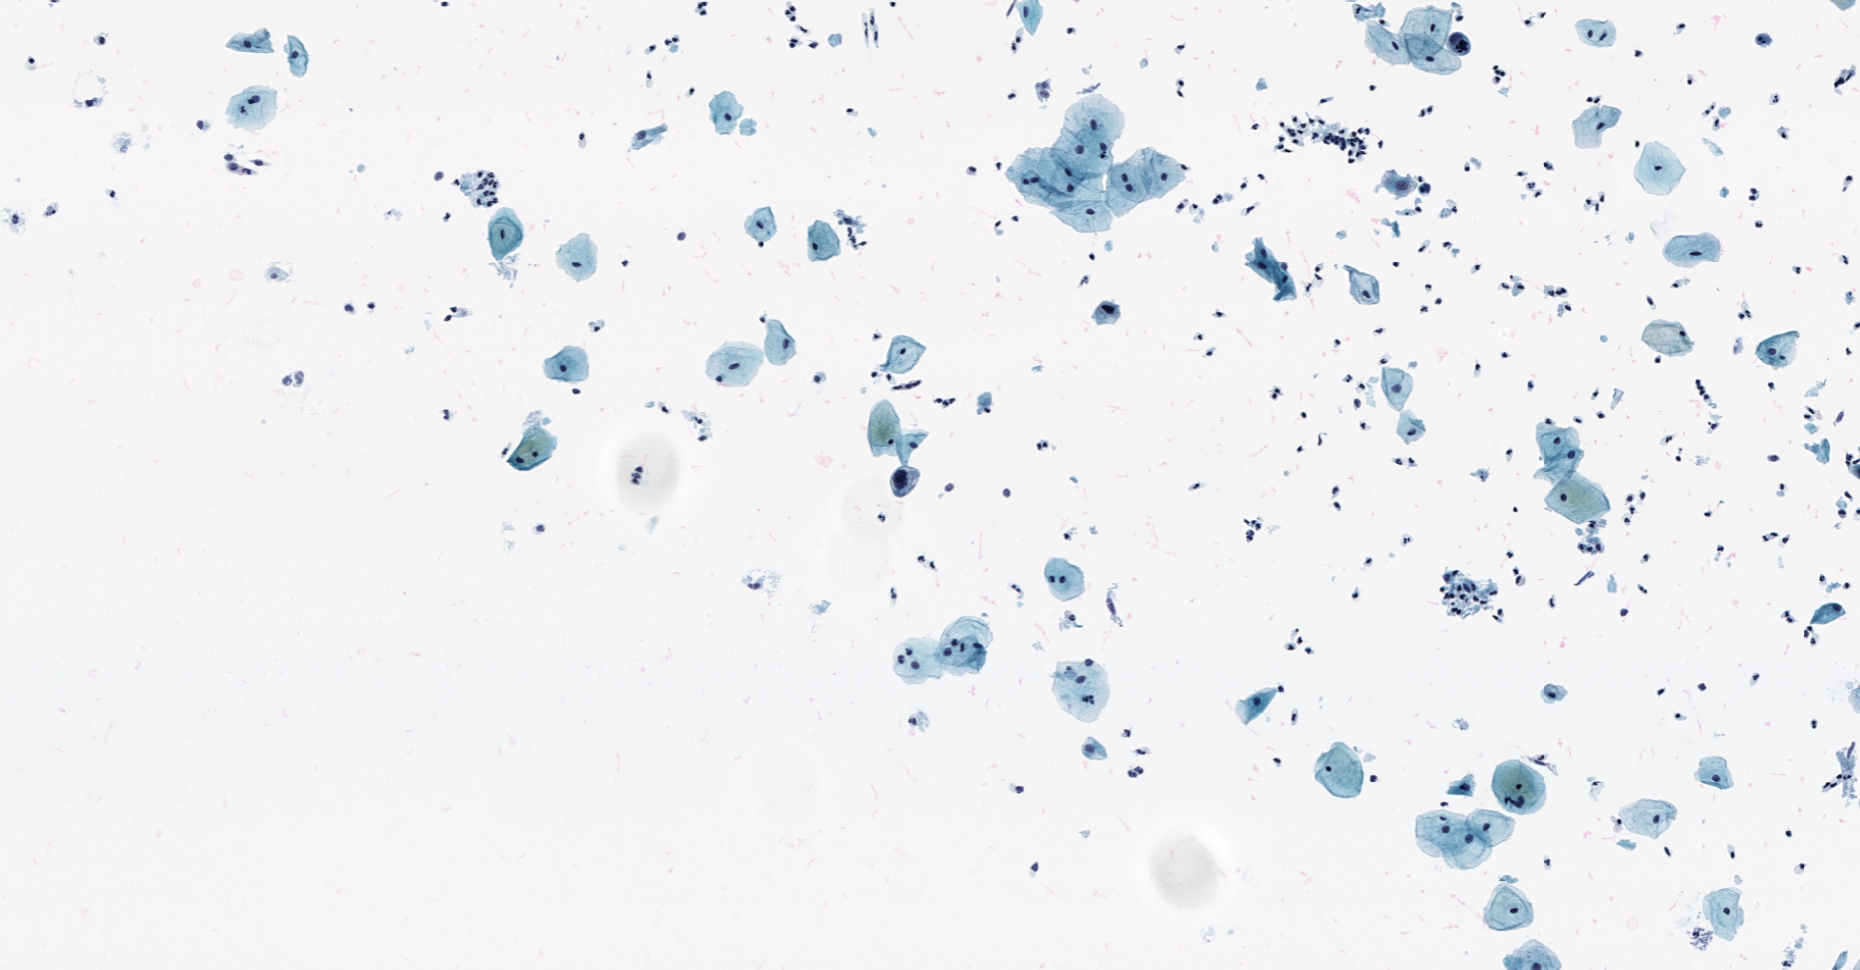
Pap test, light microscopy.
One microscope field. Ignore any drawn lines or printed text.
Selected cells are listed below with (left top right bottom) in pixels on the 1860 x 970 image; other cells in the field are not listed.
- (878 461 937 508): high-grade squamous intraepithelial lesion (HSIL)
- (1077 284 1136 343): atypical squamous cells, cannot exclude HSIL (ASC-H)
- (1526 458 1629 533): pregnancy-associated change